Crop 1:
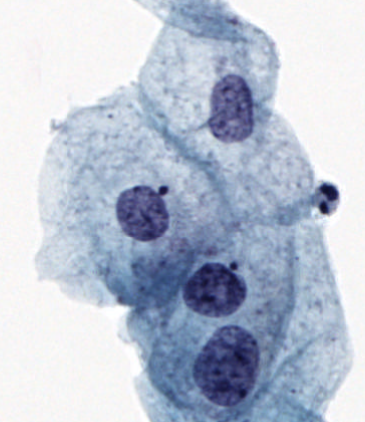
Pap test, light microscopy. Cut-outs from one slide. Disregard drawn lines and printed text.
Read as low-grade squamous intraepithelial lesion (LSIL).
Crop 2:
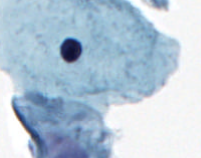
Read as superficial squamous cell(s).
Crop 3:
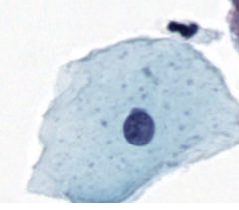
Interpretation: intermediate squamous cell(s).
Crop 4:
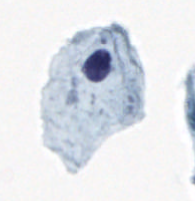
Intermediate squamous cell(s).
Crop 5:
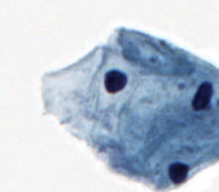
Interpretation: superficial squamous cell(s).
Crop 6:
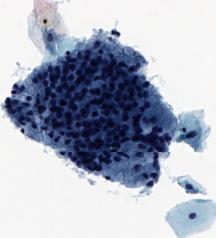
The finding here is high-grade squamous intraepithelial lesion (HSIL).